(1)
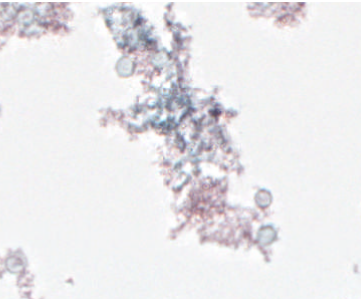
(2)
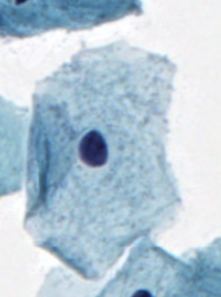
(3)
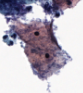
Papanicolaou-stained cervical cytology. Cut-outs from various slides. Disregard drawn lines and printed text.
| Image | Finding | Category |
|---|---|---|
| 1 | fungal organisms morphologically consistent with Candida spp. | organism |
| 2 | intermediate squamous cell(s) | normal cellular component |
| 3 | superficial squamous cell(s) | normal cellular component |